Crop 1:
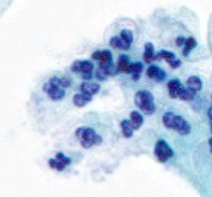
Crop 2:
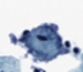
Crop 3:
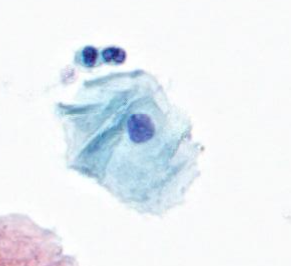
Cervical cytology, Papanicolaou stain.
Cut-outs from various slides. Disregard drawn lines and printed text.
Crop 1: neutrophil(s)
Crop 2: shift in flora suggestive of bacterial vaginosis
Crop 3: intermediate squamous cell(s)